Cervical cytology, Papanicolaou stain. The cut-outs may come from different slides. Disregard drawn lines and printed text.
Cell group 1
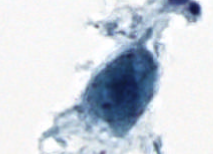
Seen here: squamous metaplasia (category: non-neoplastic finding).
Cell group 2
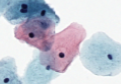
Superficial squamous cell(s). Category: normal cellular component.
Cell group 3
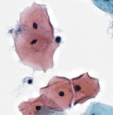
Read as superficial squamous cell(s).
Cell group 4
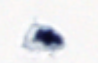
The finding here is neutrophil(s).
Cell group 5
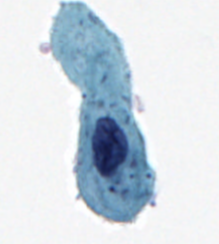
Parabasal cell(s).
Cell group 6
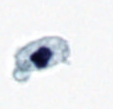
Interpretation: neutrophil(s).
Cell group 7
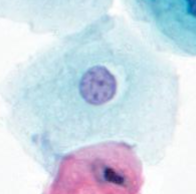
The finding here is intermediate squamous cell(s).
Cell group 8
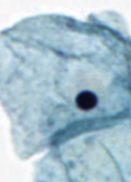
Seen here: superficial squamous cell(s) (category: normal cellular component).